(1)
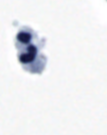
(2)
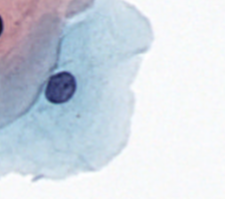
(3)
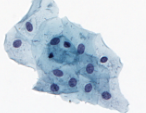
Pap test, light microscopy.
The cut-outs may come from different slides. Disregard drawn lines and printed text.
Image 1: neutrophil(s)
Image 2: intermediate squamous cell(s)
Image 3: intermediate squamous cell(s)